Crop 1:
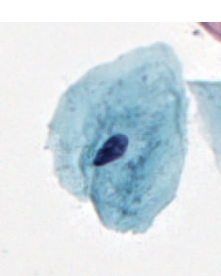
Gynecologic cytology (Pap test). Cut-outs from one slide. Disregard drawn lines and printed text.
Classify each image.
The finding here is intermediate squamous cell(s).
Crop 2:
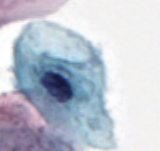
This shows intermediate squamous cell(s).
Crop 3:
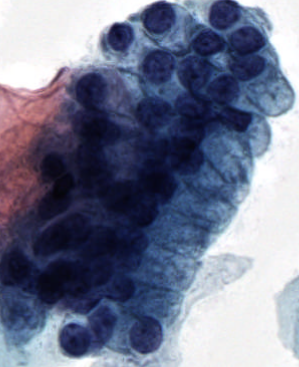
Endocervical glandular cell(s).
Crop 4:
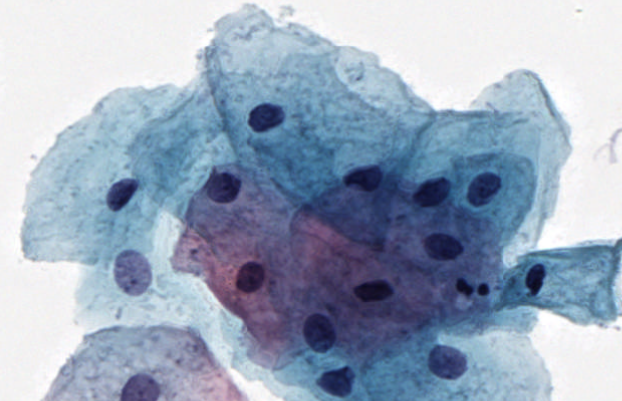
Intermediate squamous cell(s).
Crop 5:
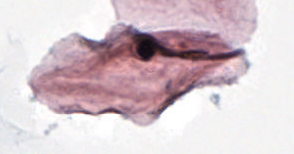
Seen here: superficial squamous cell(s) (category: normal cellular component).